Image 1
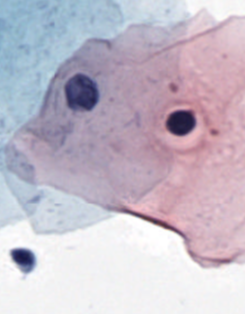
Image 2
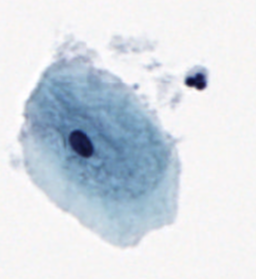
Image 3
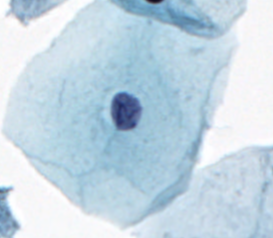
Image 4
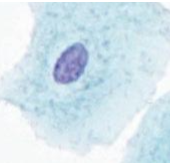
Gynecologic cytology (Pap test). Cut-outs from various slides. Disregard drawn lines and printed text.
Image 1: superficial squamous cell(s)
Image 2: superficial squamous cell(s)
Image 3: intermediate squamous cell(s)
Image 4: intermediate squamous cell(s)